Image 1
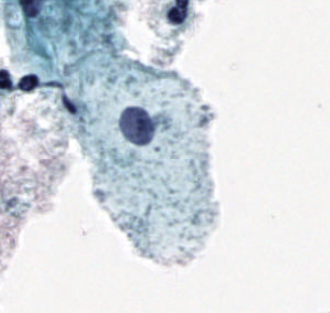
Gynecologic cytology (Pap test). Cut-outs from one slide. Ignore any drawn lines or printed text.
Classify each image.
Read as intermediate squamous cell(s).
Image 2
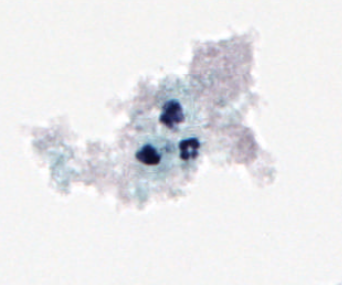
Polymorphonuclear neutrophil(s).
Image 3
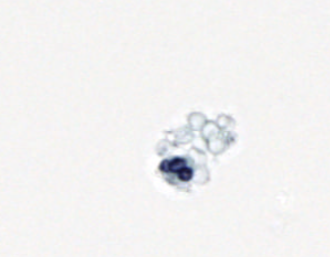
Read as polymorphonuclear neutrophil(s).
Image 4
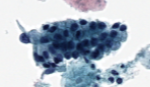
Interpretation: endocervical cell(s).
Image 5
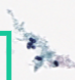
The finding here is polymorphonuclear neutrophil(s).